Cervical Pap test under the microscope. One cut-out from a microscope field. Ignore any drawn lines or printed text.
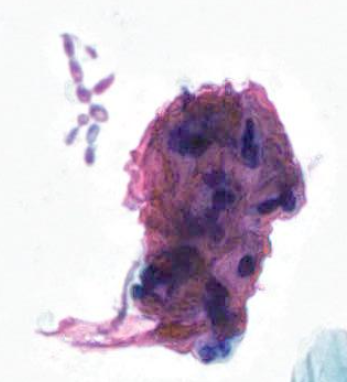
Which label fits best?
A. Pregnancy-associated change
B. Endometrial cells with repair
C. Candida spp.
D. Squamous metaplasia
C. Candida spp.